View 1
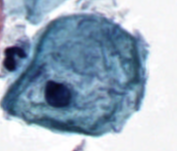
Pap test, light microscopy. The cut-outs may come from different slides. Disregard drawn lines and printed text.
Seen here: intermediate squamous cell(s) (category: normal cellular component).
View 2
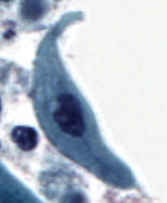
Seen here: squamous metaplasia (category: non-neoplastic finding).
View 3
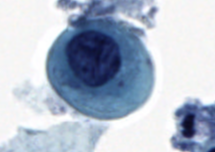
Atypical squamous cells, cannot exclude HSIL (ASC-H).